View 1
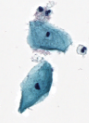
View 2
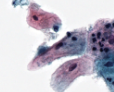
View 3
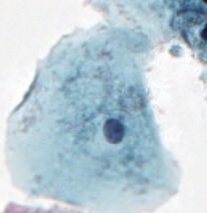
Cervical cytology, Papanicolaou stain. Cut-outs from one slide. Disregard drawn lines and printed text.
View 1: superficial squamous cell(s)
View 2: superficial squamous cell(s)
View 3: superficial squamous cell(s)